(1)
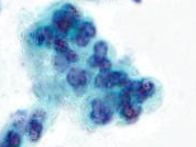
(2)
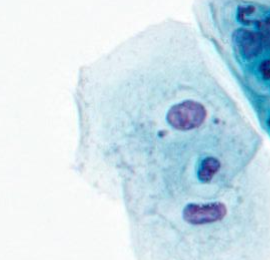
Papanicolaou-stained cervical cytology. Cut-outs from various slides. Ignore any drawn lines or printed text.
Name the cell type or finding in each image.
Image 1: polymorphonuclear neutrophil(s)
Image 2: intermediate squamous cell(s)